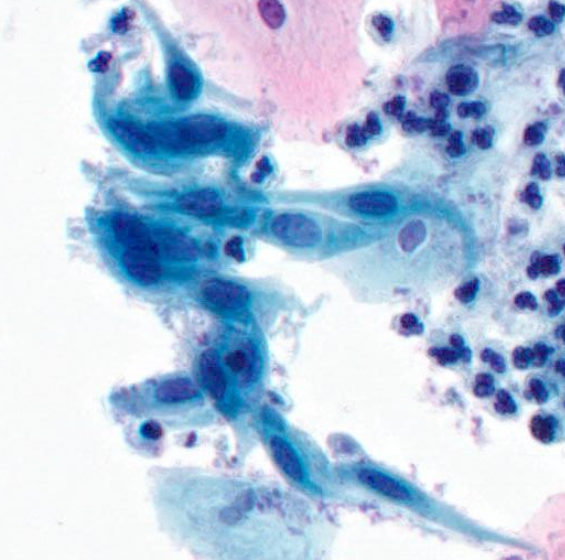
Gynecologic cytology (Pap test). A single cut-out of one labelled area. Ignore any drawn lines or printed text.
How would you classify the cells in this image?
Squamous metaplasia. Category: non-neoplastic finding.